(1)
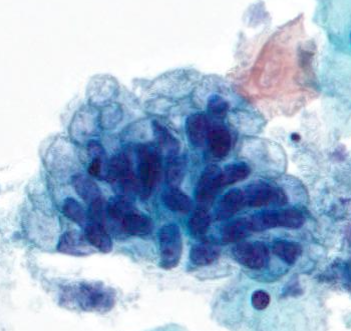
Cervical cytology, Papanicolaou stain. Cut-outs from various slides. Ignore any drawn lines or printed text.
Finding: endocervical glandular cell(s)
Category: normal cellular component
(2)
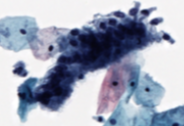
Finding: endocervical glandular cell(s)
Category: normal cellular component
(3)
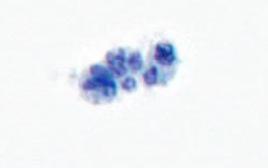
Finding: polymorphonuclear neutrophil(s)
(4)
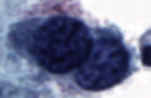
Finding: HSIL
Category: epithelial cell abnormality, squamous
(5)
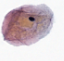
Finding: superficial squamous cell(s)
Category: normal cellular component
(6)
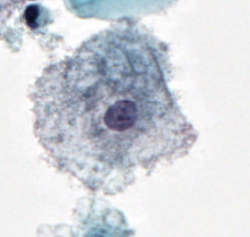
Finding: intermediate squamous cell(s)
Category: normal cellular component